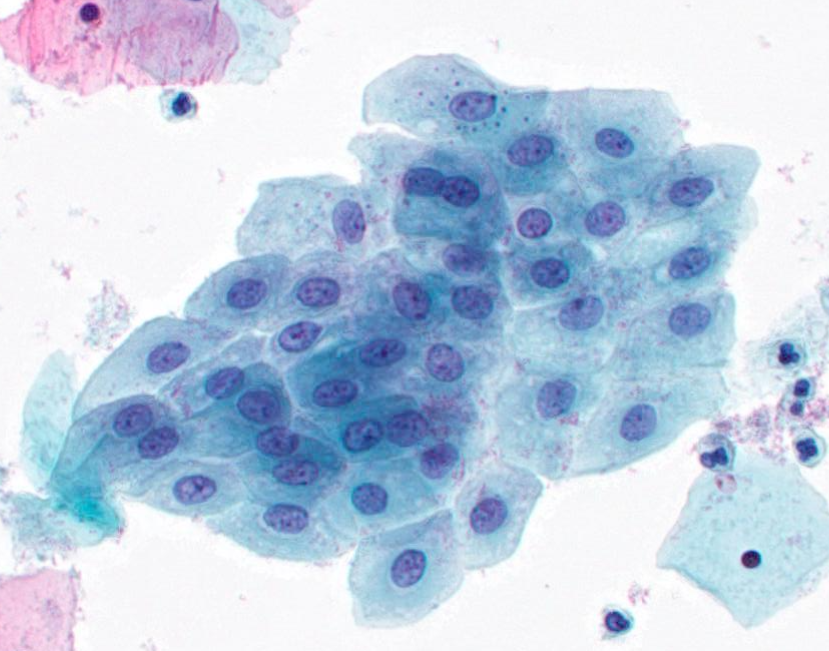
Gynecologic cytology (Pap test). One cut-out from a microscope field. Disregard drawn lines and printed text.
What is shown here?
Intermediate squamous cell(s).